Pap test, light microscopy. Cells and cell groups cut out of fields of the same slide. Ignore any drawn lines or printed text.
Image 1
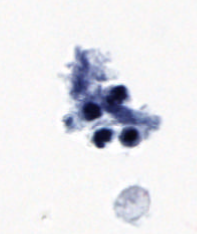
Polymorphonuclear neutrophil(s).
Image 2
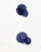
This shows atypical squamous cells, cannot exclude HSIL (ASC-H).
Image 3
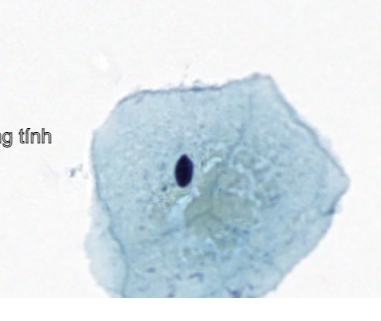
This shows superficial squamous cell(s).
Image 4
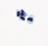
This shows polymorphonuclear neutrophil(s).
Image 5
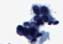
This shows high-grade squamous intraepithelial lesion (HSIL).
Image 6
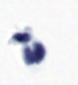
Polymorphonuclear neutrophil(s).
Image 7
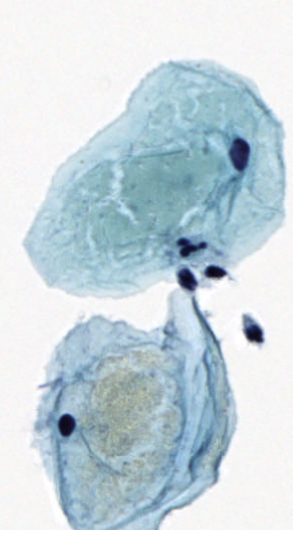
Superficial squamous cell(s). Category: normal cellular component.
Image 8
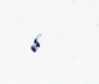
Interpretation: polymorphonuclear neutrophil(s).